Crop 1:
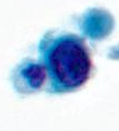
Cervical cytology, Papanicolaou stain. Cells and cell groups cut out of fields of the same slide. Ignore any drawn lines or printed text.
HSIL. Category: epithelial cell abnormality, squamous.
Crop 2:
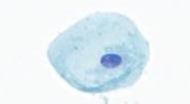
Read as intermediate squamous cell(s).
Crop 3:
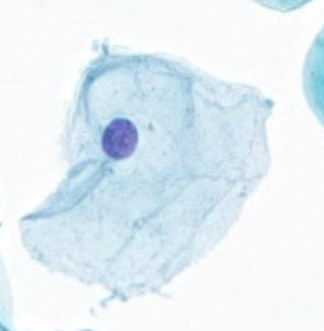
Intermediate squamous cell(s). Category: normal cellular component.